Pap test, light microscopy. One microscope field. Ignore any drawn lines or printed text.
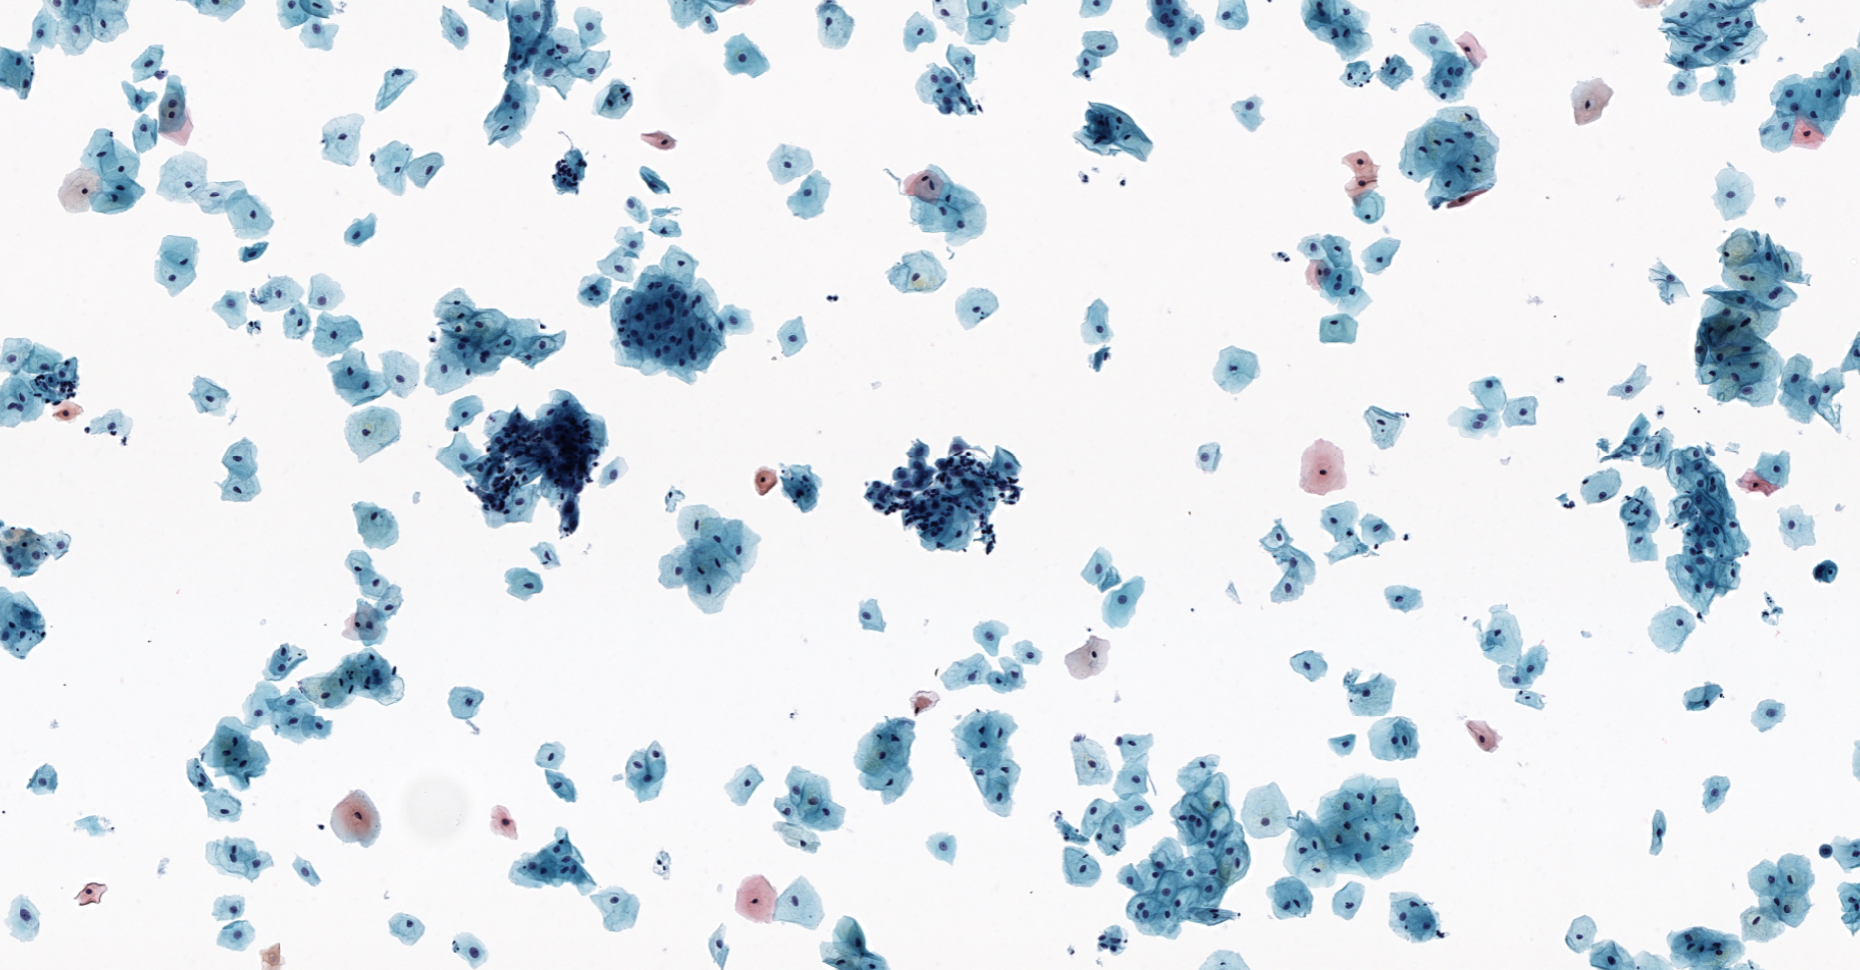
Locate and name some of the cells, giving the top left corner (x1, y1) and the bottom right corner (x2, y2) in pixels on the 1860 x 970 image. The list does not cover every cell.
1. ASC-US: x1=780, y1=465, x2=826, y2=523
2. ASC-H: x1=850, y1=416, x2=1075, y2=582